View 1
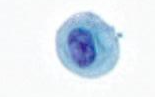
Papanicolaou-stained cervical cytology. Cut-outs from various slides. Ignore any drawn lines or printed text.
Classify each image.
Seen here: parabasal cell(s) (category: normal cellular component).
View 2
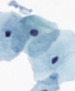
Interpretation: intermediate squamous cell(s).
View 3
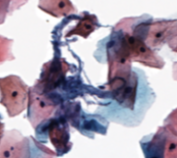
Seen here: Candida spp. (category: organism).
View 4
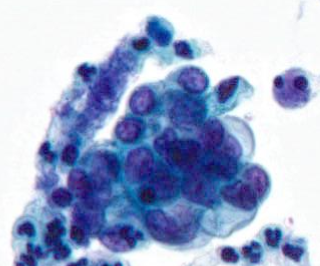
This shows HSIL.
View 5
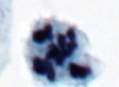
This shows polymorphonuclear neutrophil(s).
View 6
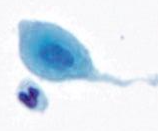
The finding here is squamous metaplasia.